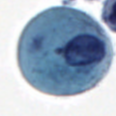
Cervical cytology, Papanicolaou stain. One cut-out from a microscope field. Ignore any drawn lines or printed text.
Parabasal cell(s). Category: normal cellular component.